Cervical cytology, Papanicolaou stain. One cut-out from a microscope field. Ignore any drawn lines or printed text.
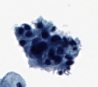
High-grade squamous intraepithelial lesion (HSIL).